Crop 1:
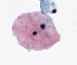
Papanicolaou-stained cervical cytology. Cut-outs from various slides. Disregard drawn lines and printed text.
Superficial squamous cell(s).
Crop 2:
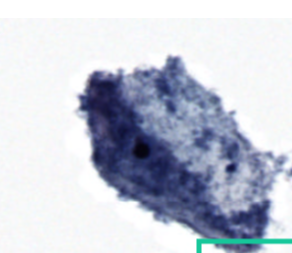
Interpretation: Gardnerella vaginalis.